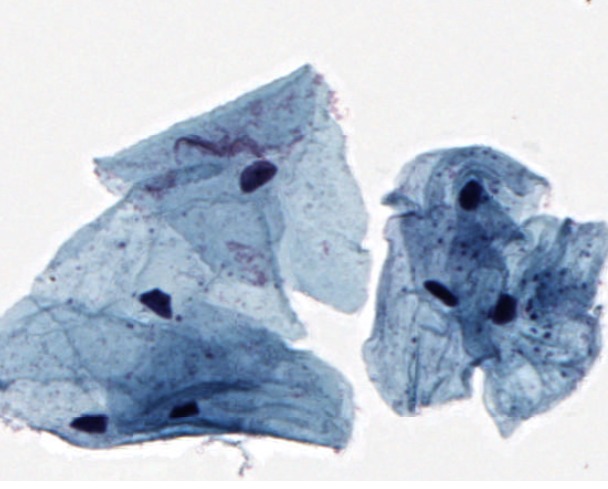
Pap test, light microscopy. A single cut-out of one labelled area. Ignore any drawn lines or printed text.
{"finding": "intermediate squamous cell(s)", "category": "normal cellular component"}